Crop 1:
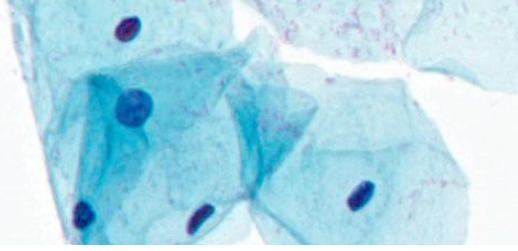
Gynecologic cytology (Pap test).
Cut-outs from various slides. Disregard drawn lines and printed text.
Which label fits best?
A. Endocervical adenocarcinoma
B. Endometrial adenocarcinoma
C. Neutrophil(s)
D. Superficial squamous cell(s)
D. Superficial squamous cell(s)
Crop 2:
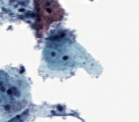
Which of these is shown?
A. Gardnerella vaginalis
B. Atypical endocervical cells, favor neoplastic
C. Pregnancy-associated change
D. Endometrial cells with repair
A. Gardnerella vaginalis
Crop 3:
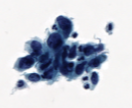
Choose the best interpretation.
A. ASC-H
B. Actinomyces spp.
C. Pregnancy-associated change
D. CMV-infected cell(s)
A. ASC-H